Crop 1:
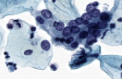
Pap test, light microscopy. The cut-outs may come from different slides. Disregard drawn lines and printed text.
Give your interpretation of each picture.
Read as high-grade squamous intraepithelial lesion (HSIL).
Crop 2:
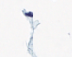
Interpretation: neutrophil(s).
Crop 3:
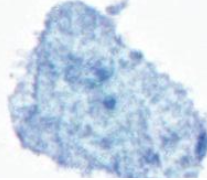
Gardnerella vaginalis (shift in flora suggestive of bacterial vaginosis). Category: organism.
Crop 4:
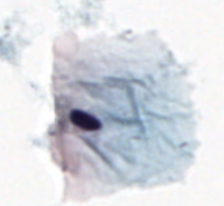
The finding here is superficial squamous cell(s).
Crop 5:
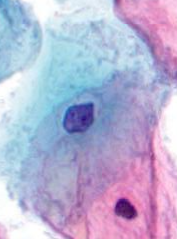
ASC-US. Category: epithelial cell abnormality, squamous.